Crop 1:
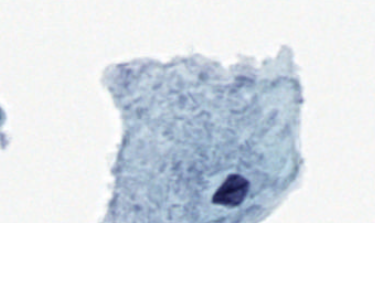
Papanicolaou-stained cervical cytology.
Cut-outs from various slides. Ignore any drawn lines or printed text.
Intermediate squamous cell(s).
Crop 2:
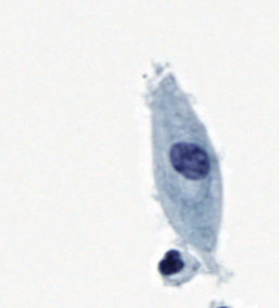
Interpretation: intermediate squamous cell(s).
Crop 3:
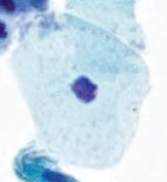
This shows superficial squamous cell(s).
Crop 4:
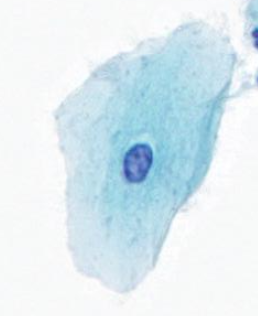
Intermediate squamous cell(s).
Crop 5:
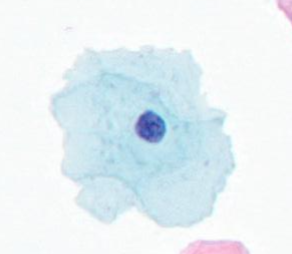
Read as intermediate squamous cell(s).
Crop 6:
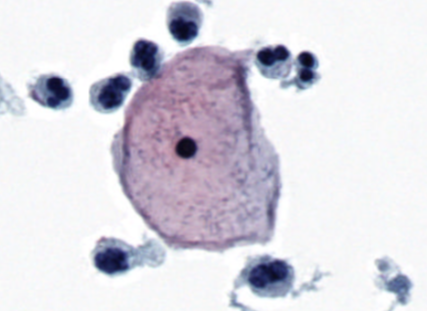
Interpretation: superficial squamous cell(s).